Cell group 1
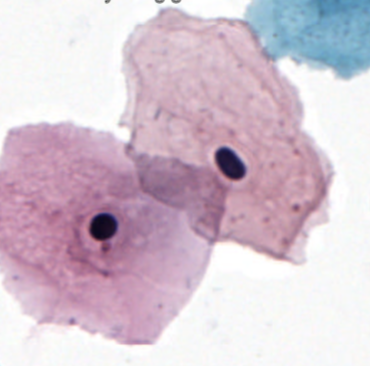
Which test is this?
Gynecologic cytology (Pap test).
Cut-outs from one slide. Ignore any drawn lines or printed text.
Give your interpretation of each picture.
Read as superficial squamous cell(s).
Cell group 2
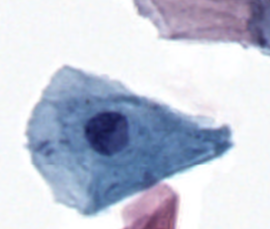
Intermediate squamous cell(s).
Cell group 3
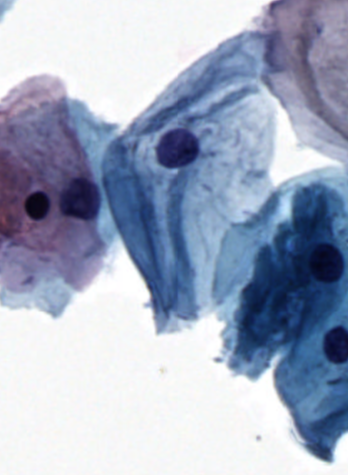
The finding here is intermediate squamous cell(s).
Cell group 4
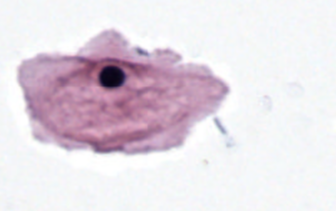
This shows superficial squamous cell(s).
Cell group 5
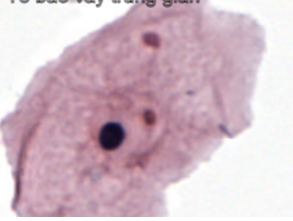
Superficial squamous cell(s). Category: normal cellular component.
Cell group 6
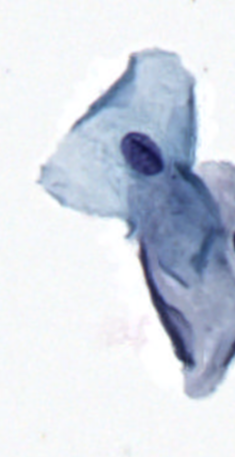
Intermediate squamous cell(s). Category: normal cellular component.
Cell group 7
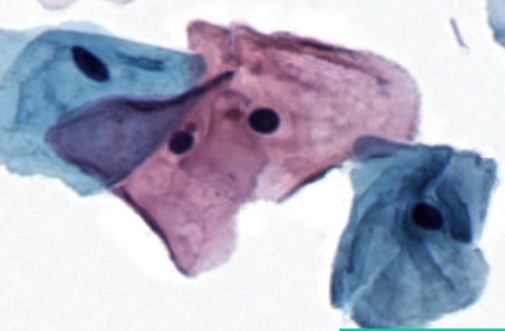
Superficial squamous cell(s).
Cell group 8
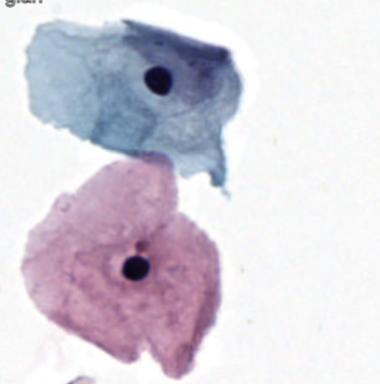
The finding here is superficial squamous cell(s).